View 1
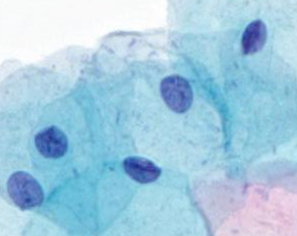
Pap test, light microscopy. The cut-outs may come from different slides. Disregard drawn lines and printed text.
Intermediate squamous cell(s).
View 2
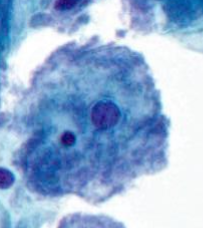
Seen here: Gardnerella vaginalis (category: organism).
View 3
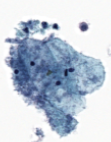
Gardnerella vaginalis. Category: organism.
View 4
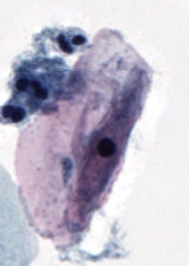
Read as superficial squamous cell(s).
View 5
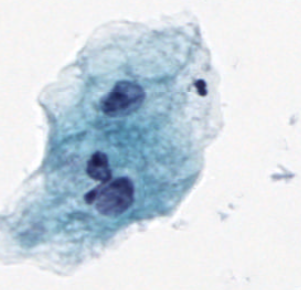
Read as intermediate squamous cell(s).